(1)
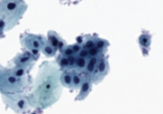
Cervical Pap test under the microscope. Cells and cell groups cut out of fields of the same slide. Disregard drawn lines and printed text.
Finding: ASC-H
Category: epithelial cell abnormality, squamous
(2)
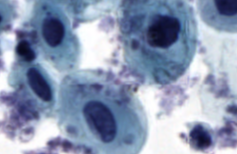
Finding: ASC-H
Category: epithelial cell abnormality, squamous
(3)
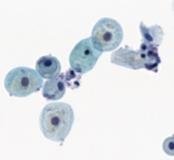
Finding: parabasal cell(s)
Category: normal cellular component